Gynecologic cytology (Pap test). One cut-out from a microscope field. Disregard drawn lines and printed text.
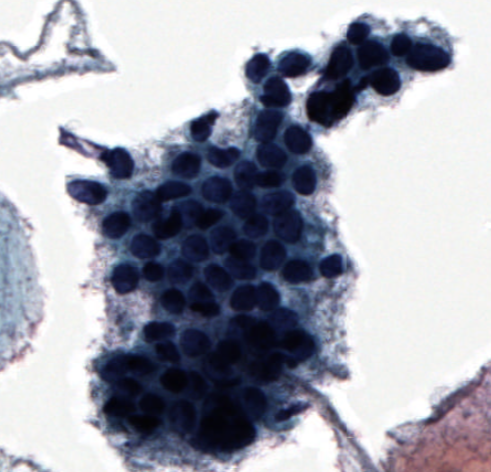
{"finding": "endocervical cell(s)", "category": "normal cellular component"}